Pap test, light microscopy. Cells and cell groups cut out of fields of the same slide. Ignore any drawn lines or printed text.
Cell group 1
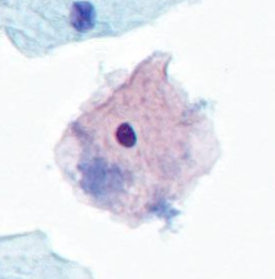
Finding: superficial squamous cell(s)
Category: normal cellular component
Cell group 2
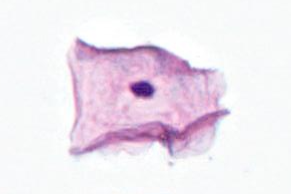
Finding: superficial squamous cell(s)
Category: normal cellular component
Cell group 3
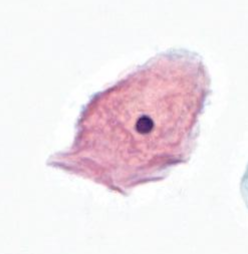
Finding: superficial squamous cell(s)
Category: normal cellular component
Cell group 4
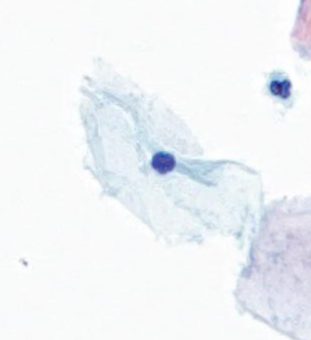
Finding: superficial squamous cell(s)
Category: normal cellular component